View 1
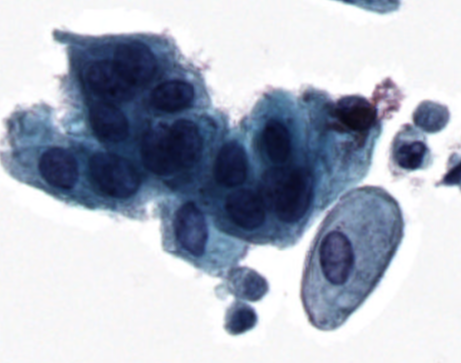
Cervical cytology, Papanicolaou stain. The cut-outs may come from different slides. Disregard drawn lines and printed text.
{"finding": "squamous metaplasia", "category": "non-neoplastic finding"}
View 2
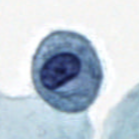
{"finding": "parabasal cell(s)", "category": "normal cellular component"}
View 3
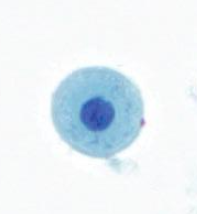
{"finding": "squamous metaplasia", "category": "non-neoplastic finding"}
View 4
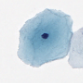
{"finding": "intermediate squamous cell(s)", "category": "normal cellular component"}
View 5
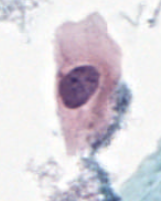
{"finding": "ASC-US", "category": "epithelial cell abnormality, squamous"}
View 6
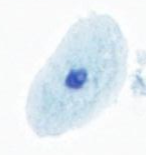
{"finding": "intermediate squamous cell(s)", "category": "normal cellular component"}